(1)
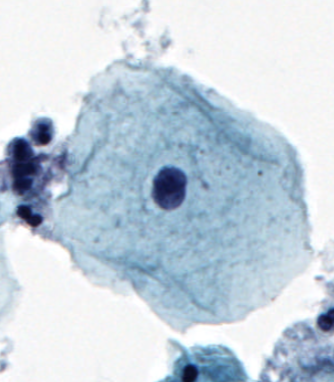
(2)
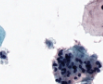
Gynecologic cytology (Pap test).
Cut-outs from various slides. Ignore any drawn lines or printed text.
{"image_1": "intermediate squamous cell(s)", "image_2": "Trichomonas vaginalis"}